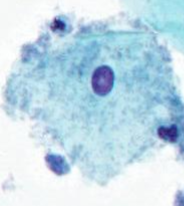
Cervical cytology, Papanicolaou stain.
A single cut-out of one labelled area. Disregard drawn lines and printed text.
Shift in flora suggestive of bacterial vaginosis.